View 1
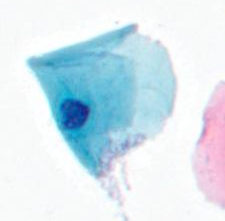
Pap test, light microscopy.
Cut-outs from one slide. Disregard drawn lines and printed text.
Finding: intermediate squamous cell(s)
Category: normal cellular component
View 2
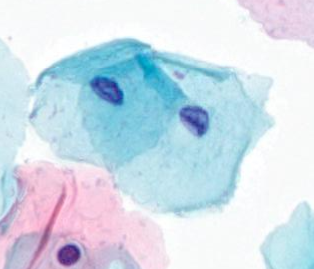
Finding: intermediate squamous cell(s)
Category: normal cellular component
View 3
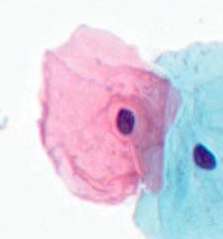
Finding: superficial squamous cell(s)
Category: normal cellular component
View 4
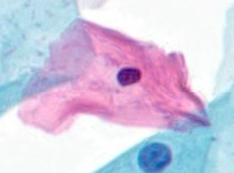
Finding: superficial squamous cell(s)
Category: normal cellular component
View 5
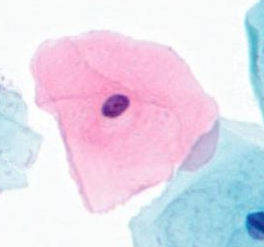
Finding: superficial squamous cell(s)
Category: normal cellular component